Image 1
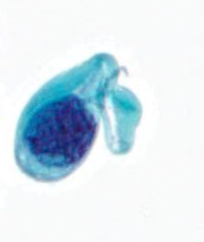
Cervical Pap test under the microscope.
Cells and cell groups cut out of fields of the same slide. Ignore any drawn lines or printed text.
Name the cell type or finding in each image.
Interpretation: high-grade squamous intraepithelial lesion (HSIL).
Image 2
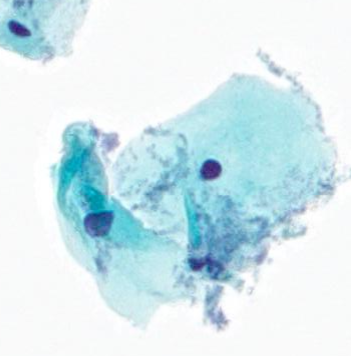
The finding here is intermediate squamous cell(s).
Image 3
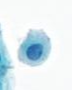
Squamous metaplasia.
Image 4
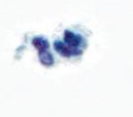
Neutrophil(s).
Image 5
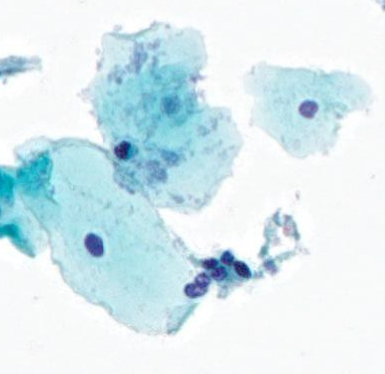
Intermediate squamous cell(s). Category: normal cellular component.